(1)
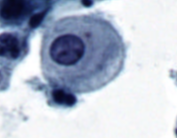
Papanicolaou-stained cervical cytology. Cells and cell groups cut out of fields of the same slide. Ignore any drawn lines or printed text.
Read as squamous metaplasia.
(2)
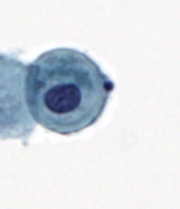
The finding here is squamous metaplasia.
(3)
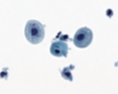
Read as squamous metaplasia.
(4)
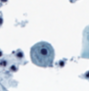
Squamous metaplasia. Category: non-neoplastic finding.
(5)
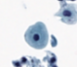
This shows squamous metaplasia.
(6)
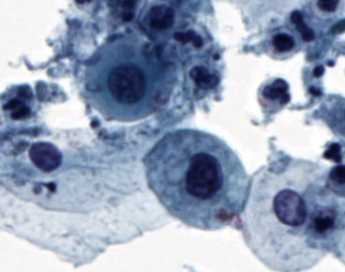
Seen here: squamous metaplasia (category: non-neoplastic finding).